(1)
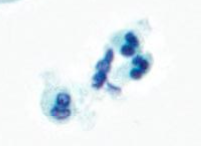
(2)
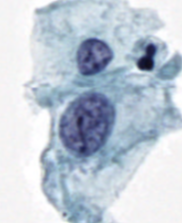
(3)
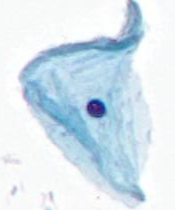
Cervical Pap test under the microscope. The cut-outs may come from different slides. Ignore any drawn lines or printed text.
Image 1: neutrophil(s)
Image 2: ASC-US
Image 3: superficial squamous cell(s)